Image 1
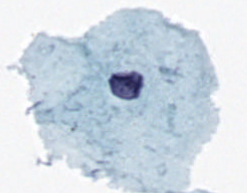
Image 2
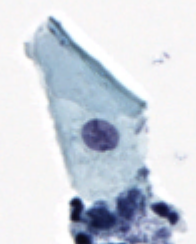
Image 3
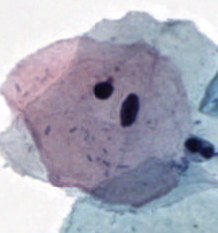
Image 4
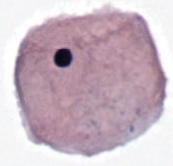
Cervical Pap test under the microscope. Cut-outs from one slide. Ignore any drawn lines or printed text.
Image 1: intermediate squamous cell(s)
Image 2: intermediate squamous cell(s)
Image 3: superficial squamous cell(s)
Image 4: superficial squamous cell(s)